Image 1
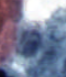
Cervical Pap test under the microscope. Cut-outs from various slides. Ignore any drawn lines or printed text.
Read as Trichomonas vaginalis.
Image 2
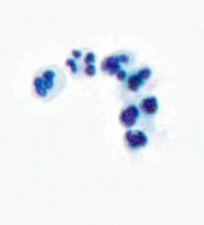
Interpretation: polymorphonuclear neutrophil(s).
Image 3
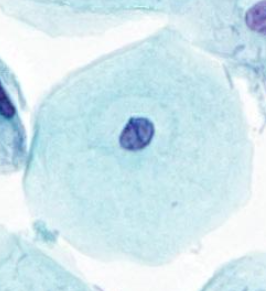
Superficial squamous cell(s).
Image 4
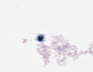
This shows lymphocyte(s).
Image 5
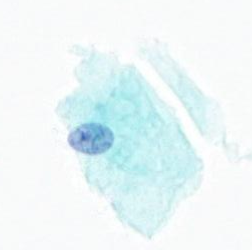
Seen here: intermediate squamous cell(s) (category: normal cellular component).
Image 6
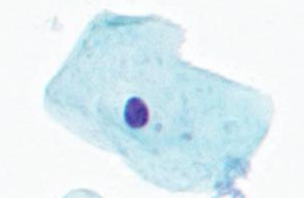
Intermediate squamous cell(s).